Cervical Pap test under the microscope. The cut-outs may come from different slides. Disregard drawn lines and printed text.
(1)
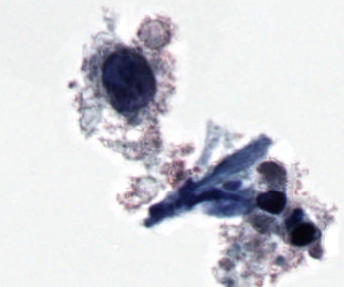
HSIL.
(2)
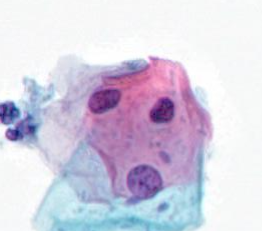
Seen here: ASC-US (category: epithelial cell abnormality, squamous).
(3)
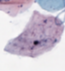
Seen here: superficial squamous cell(s) (category: normal cellular component).
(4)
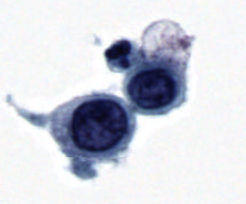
This shows ASC-H.
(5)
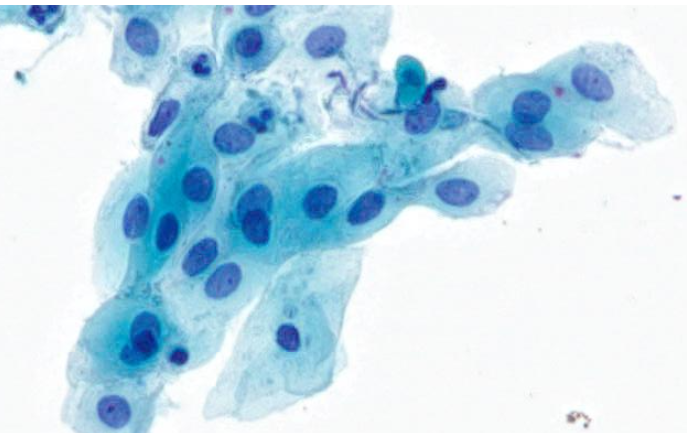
Squamous metaplasia.